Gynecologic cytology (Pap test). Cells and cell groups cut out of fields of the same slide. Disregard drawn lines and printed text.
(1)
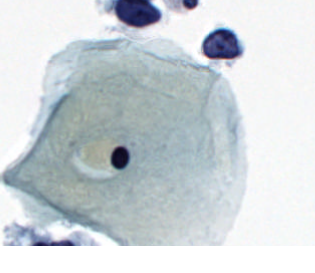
Interpretation: superficial squamous cell(s).
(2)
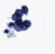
The finding here is HSIL.
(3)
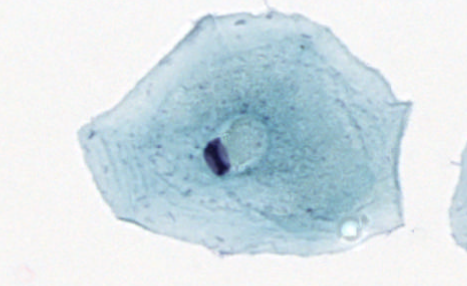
Interpretation: intermediate squamous cell(s).
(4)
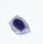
HSIL. Category: epithelial cell abnormality, squamous.
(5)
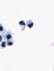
Interpretation: polymorphonuclear neutrophil(s).